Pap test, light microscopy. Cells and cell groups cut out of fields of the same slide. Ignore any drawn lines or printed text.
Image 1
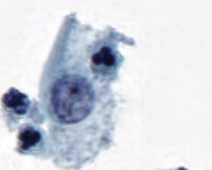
Finding: intermediate squamous cell(s)
Category: normal cellular component
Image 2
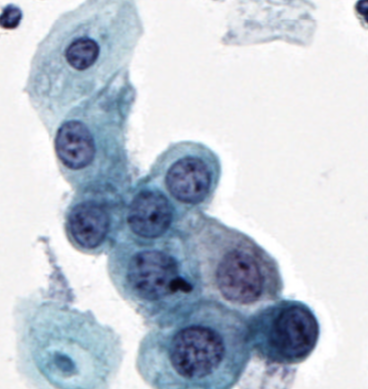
Finding: basal cell(s)
Category: normal cellular component
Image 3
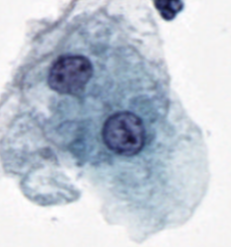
Finding: Gardnerella vaginalis (shift in flora suggestive of bacterial vaginosis)
Category: organism
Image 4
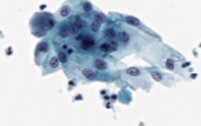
Finding: intermediate squamous cell(s)
Category: normal cellular component
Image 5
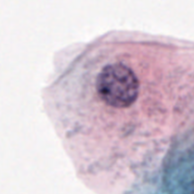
Finding: intermediate squamous cell(s)
Category: normal cellular component